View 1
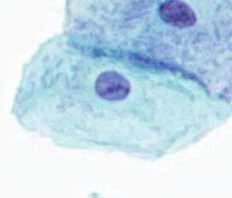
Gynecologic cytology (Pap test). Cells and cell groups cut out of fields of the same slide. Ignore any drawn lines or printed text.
Read as intermediate squamous cell(s).
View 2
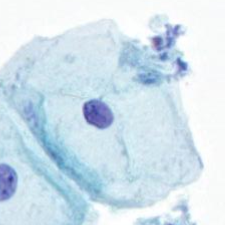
This shows intermediate squamous cell(s).
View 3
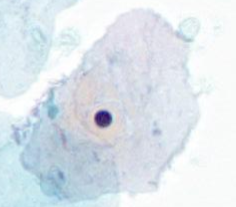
Interpretation: superficial squamous cell(s).
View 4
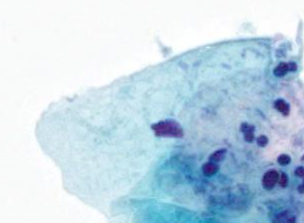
Superficial squamous cell(s). Category: normal cellular component.